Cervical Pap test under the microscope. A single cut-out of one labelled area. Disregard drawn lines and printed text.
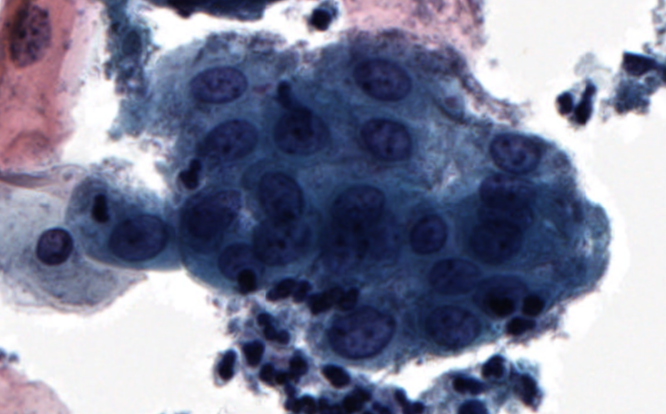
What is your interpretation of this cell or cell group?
Seen here: squamous metaplasia (category: non-neoplastic finding).